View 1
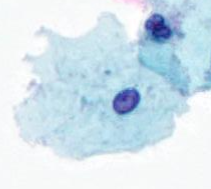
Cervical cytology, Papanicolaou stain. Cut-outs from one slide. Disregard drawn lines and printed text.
This shows intermediate squamous cell(s).
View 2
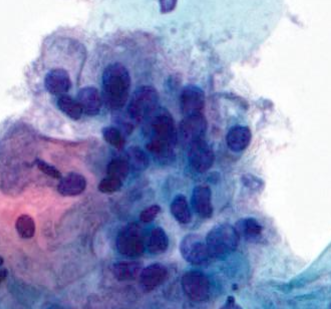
Interpretation: endocervical cell(s).
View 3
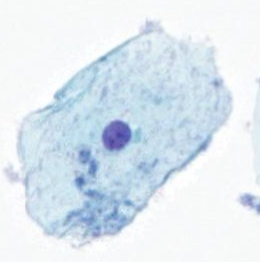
Intermediate squamous cell(s).